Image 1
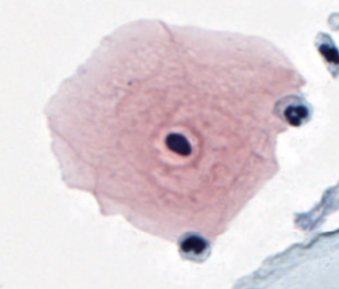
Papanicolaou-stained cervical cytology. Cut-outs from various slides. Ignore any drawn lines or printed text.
The finding here is superficial squamous cell(s).
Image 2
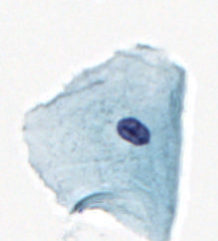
Intermediate squamous cell(s).
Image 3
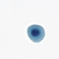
Parabasal cell(s). Category: normal cellular component.